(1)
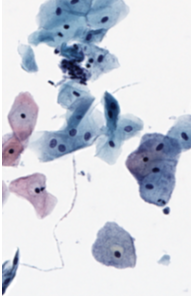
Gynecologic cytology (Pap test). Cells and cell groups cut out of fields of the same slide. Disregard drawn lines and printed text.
Fungal organisms morphologically consistent with Candida spp.
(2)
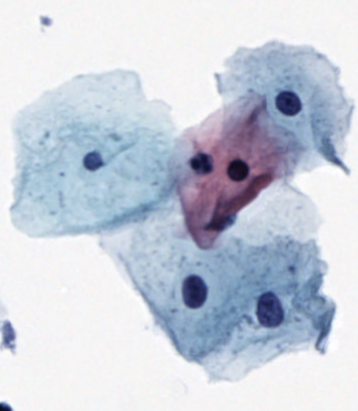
Superficial squamous cell(s). Category: normal cellular component.
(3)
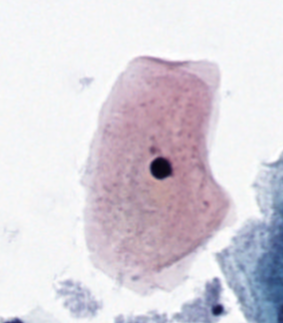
Interpretation: superficial squamous cell(s).
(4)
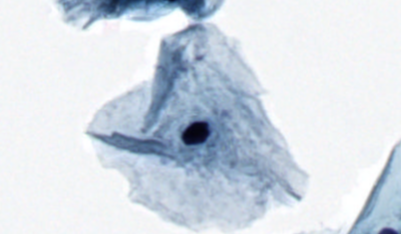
Superficial squamous cell(s).
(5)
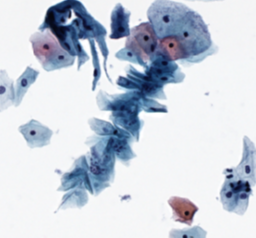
The finding here is fungal organisms morphologically consistent with Candida spp.